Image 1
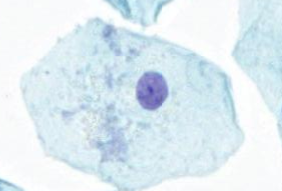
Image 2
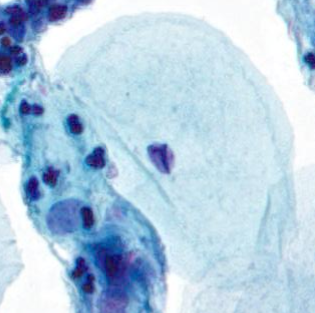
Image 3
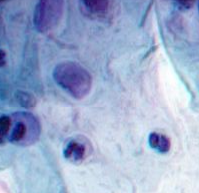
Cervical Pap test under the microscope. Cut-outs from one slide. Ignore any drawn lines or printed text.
Image 1: intermediate squamous cell(s)
Image 2: superficial squamous cell(s)
Image 3: intermediate squamous cell(s)